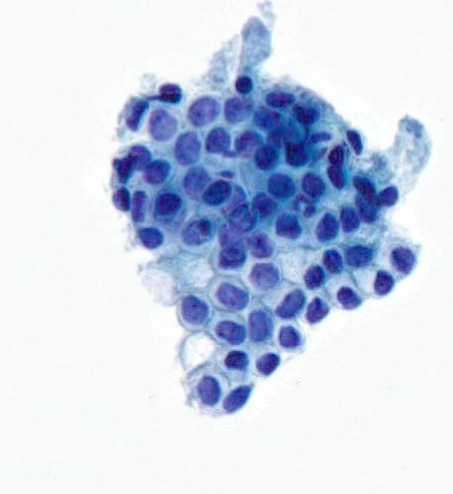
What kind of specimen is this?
Cervical Pap test under the microscope.
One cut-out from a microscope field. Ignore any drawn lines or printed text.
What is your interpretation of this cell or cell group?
The finding here is endocervical glandular cell(s).